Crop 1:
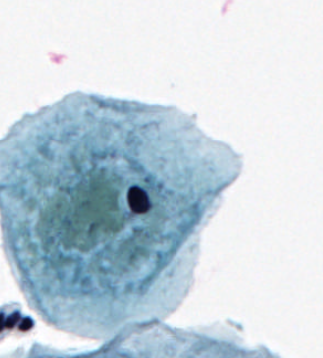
Cervical Pap test under the microscope.
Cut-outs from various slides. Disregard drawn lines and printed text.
Finding: pregnancy-associated change
Category: non-neoplastic finding
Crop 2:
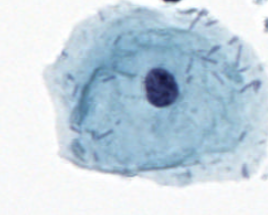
Finding: intermediate squamous cell(s)
Category: normal cellular component
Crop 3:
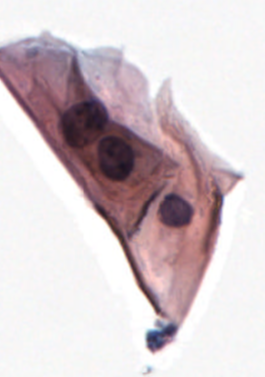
Finding: keratotic change
Category: non-neoplastic finding
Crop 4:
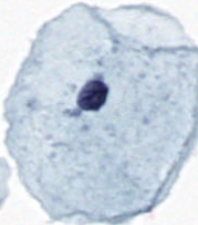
Finding: intermediate squamous cell(s)
Category: normal cellular component